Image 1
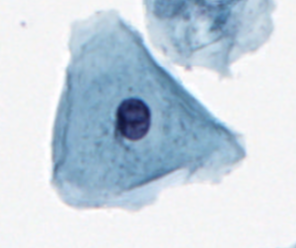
Cervical Pap test under the microscope.
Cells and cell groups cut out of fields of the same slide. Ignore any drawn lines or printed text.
Seen here: intermediate squamous cell(s) (category: normal cellular component).
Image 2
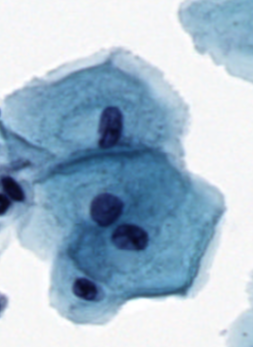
The finding here is intermediate squamous cell(s).
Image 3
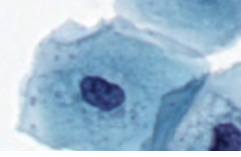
Interpretation: intermediate squamous cell(s).
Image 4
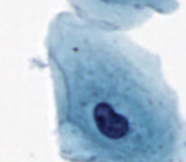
This shows intermediate squamous cell(s).
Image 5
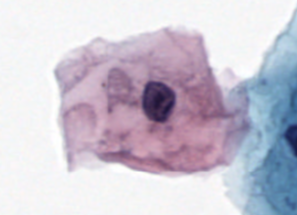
The finding here is intermediate squamous cell(s).